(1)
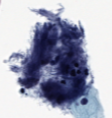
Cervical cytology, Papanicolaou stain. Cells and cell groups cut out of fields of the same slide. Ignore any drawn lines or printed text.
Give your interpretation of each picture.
Read as bacteria morphologically consistent with Actinomyces spp.
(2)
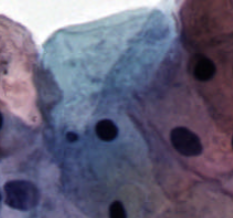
Intermediate squamous cell(s).
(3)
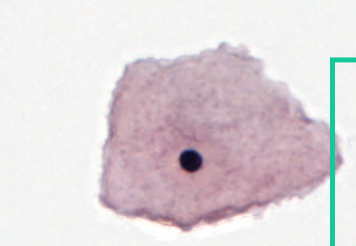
Interpretation: superficial squamous cell(s).
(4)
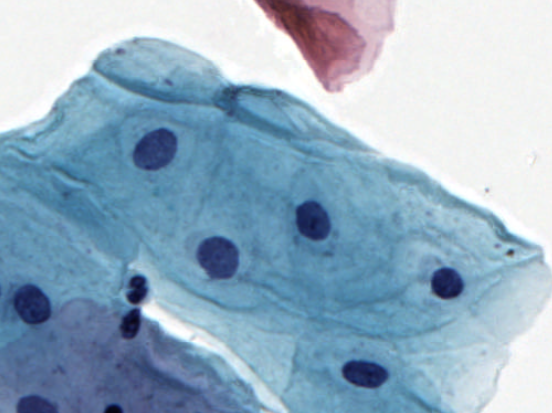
Interpretation: intermediate squamous cell(s).
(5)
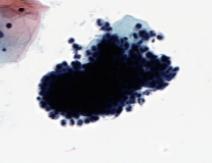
Read as neutrophil(s).